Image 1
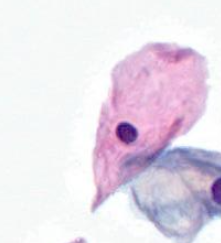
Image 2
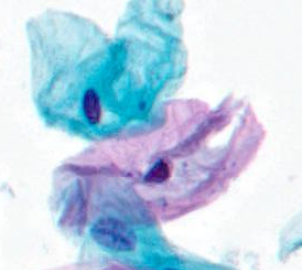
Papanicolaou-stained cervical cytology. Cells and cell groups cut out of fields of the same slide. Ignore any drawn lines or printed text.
Image 1: superficial squamous cell(s)
Image 2: atypical squamous cells of undetermined significance (ASC-US)